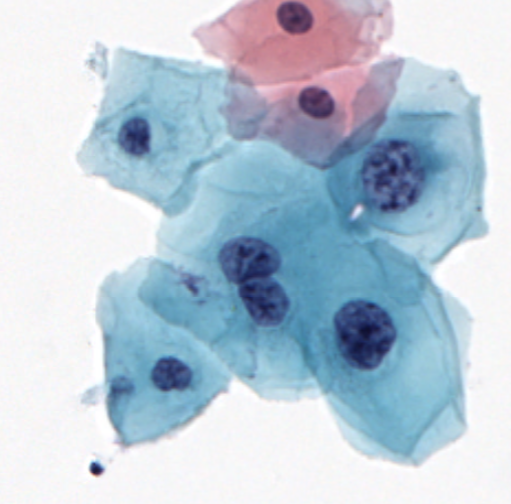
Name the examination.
Cervical cytology, Papanicolaou stain.
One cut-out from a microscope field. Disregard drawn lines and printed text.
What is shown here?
Seen here: low-grade squamous intraepithelial lesion (LSIL) (category: epithelial cell abnormality, squamous).